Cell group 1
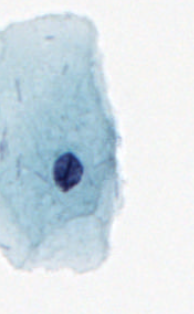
Cervical cytology, Papanicolaou stain.
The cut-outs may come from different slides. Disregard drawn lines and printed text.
This shows intermediate squamous cell(s).
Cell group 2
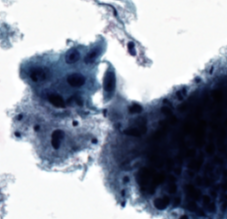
Seen here: endocervical glandular cell(s) (category: normal cellular component).
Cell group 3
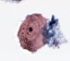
Superficial squamous cell(s). Category: normal cellular component.
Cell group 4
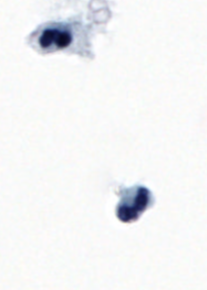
This shows neutrophil(s).
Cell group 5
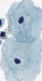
Intermediate squamous cell(s). Category: normal cellular component.
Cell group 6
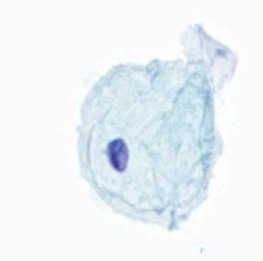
This shows intermediate squamous cell(s).
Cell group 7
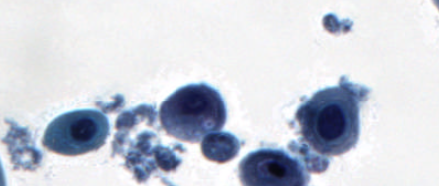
This shows parabasal cell(s).
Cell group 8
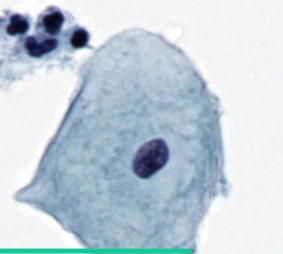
Intermediate squamous cell(s). Category: normal cellular component.